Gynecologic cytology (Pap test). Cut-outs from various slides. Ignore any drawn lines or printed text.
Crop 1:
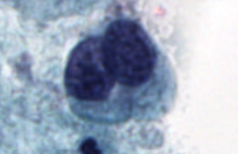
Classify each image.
Interpretation: squamous metaplasia.
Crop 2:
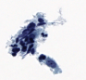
Interpretation: high-grade squamous intraepithelial lesion (HSIL).
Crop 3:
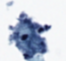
Seen here: Gardnerella vaginalis (shift in flora suggestive of bacterial vaginosis) (category: organism).
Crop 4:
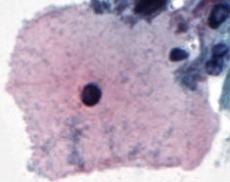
Read as superficial squamous cell(s).
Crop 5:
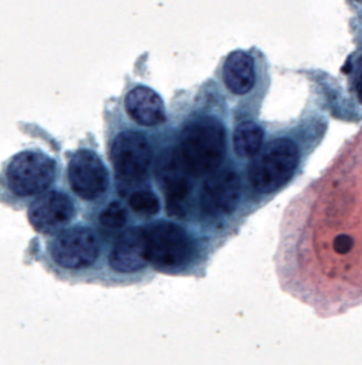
Interpretation: atypical squamous cells, cannot exclude HSIL (ASC-H).
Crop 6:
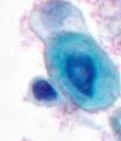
Read as high-grade squamous intraepithelial lesion (HSIL).
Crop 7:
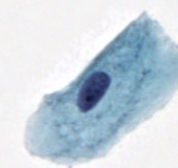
Intermediate squamous cell(s).
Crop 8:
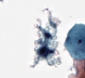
The finding here is fungal organisms morphologically consistent with Candida spp.